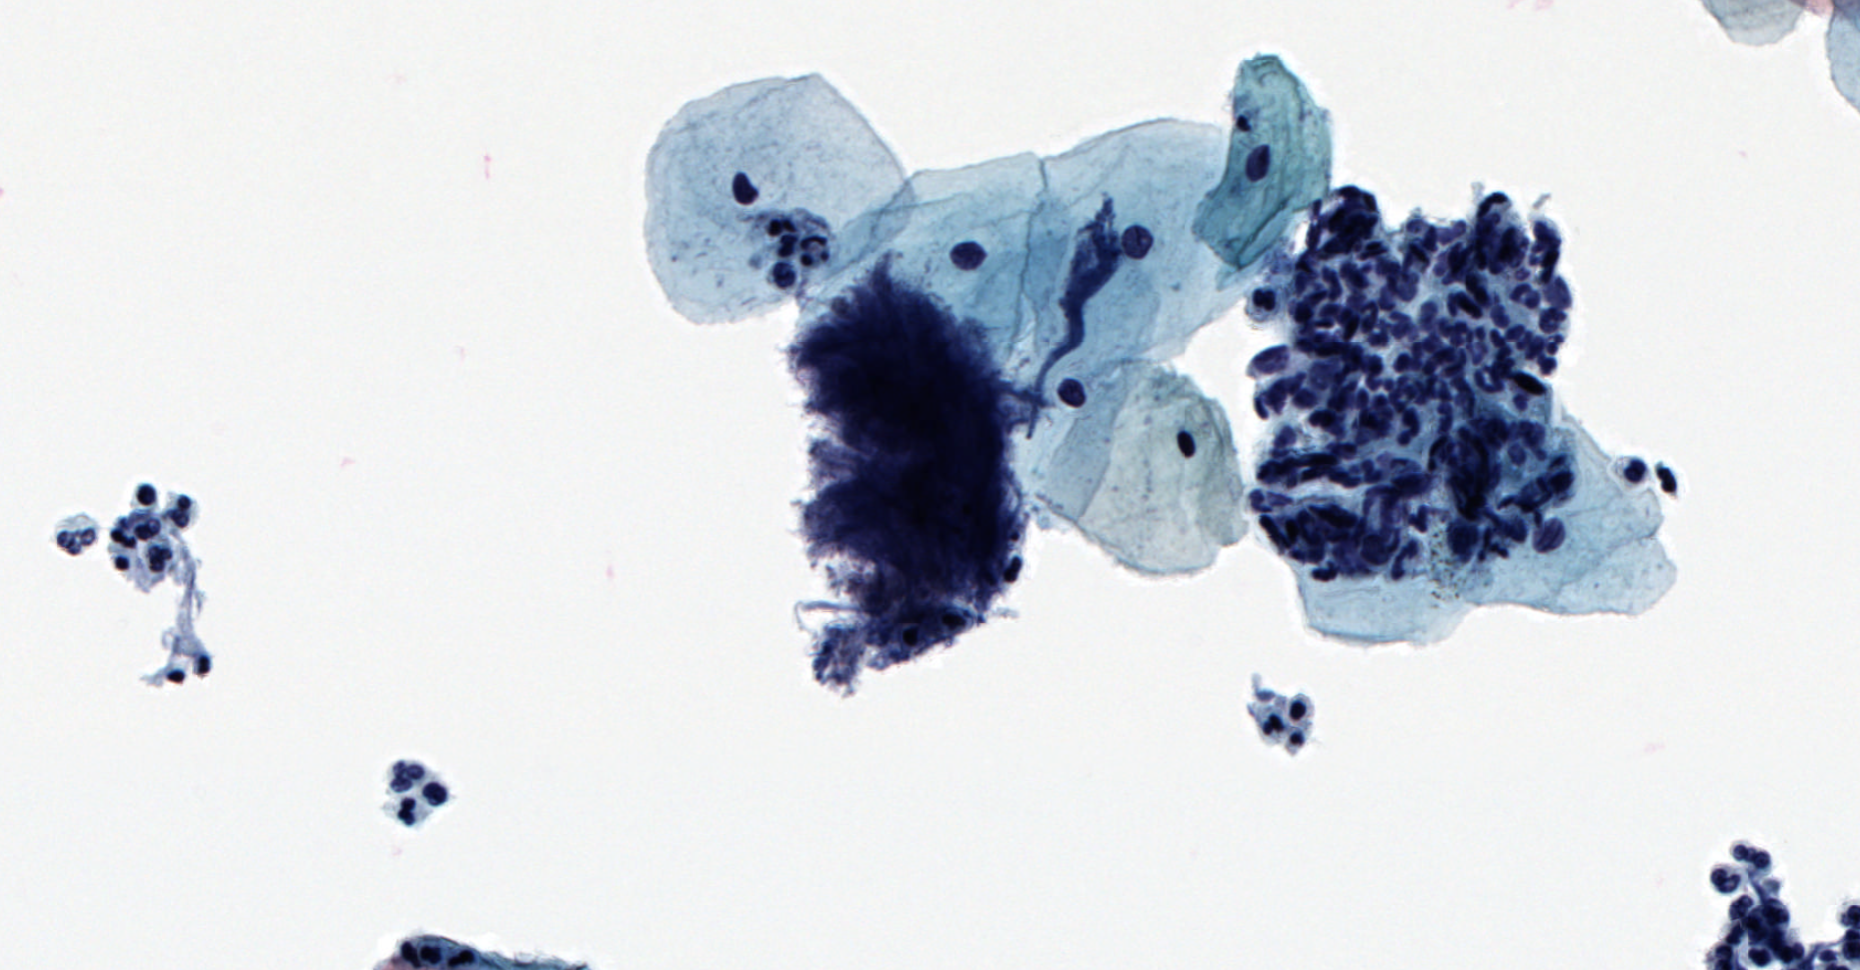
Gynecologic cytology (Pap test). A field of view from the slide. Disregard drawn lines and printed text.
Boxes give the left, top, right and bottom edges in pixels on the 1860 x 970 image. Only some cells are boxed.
Actinomyces spp. at left=710, top=272, right=1101, bottom=751
Intermediate squamous cell(s) at left=1152, top=47, right=1399, bottom=296